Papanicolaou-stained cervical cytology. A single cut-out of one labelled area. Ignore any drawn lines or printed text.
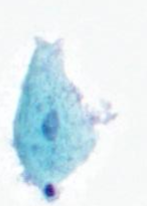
The finding here is intermediate squamous cell(s).